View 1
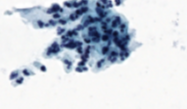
Cervical cytology, Papanicolaou stain.
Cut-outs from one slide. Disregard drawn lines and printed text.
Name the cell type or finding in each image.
Polymorphonuclear neutrophil(s).
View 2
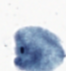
Read as Gardnerella vaginalis.
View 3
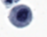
This shows parabasal cell(s).
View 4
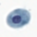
Interpretation: parabasal cell(s).
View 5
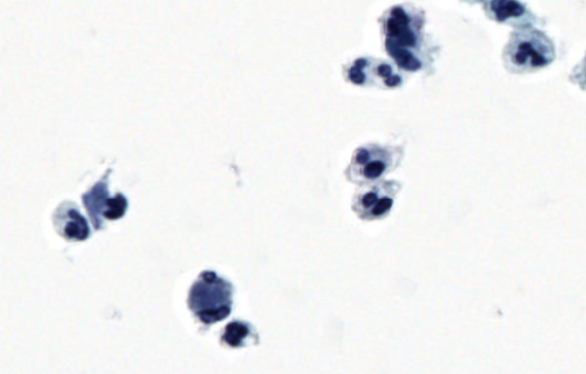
Read as polymorphonuclear neutrophil(s).
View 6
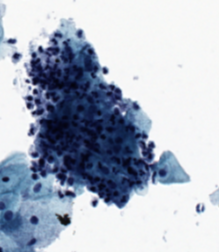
The finding here is polymorphonuclear neutrophil(s).